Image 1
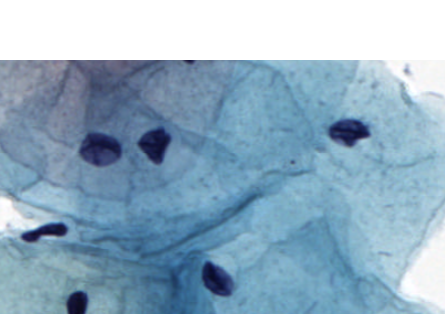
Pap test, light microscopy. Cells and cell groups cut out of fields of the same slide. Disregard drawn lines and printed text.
Seen here: intermediate squamous cell(s) (category: normal cellular component).
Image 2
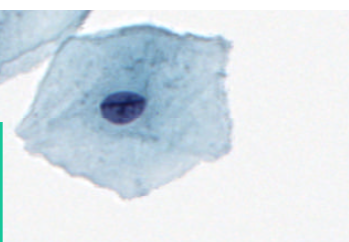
This shows intermediate squamous cell(s).
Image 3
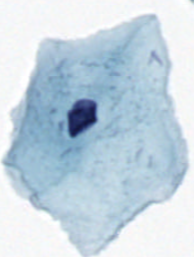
This shows intermediate squamous cell(s).
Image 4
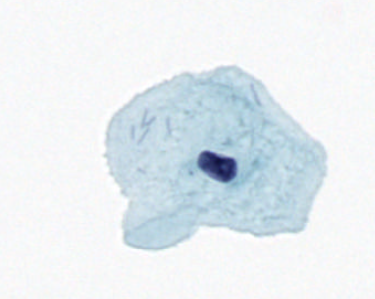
Seen here: intermediate squamous cell(s) (category: normal cellular component).
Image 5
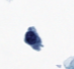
Interpretation: atypical squamous cells, cannot exclude HSIL (ASC-H).
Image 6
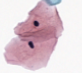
Read as superficial squamous cell(s).
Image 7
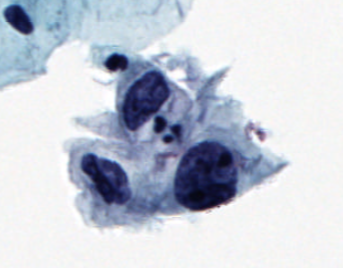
Interpretation: atypical squamous cells, cannot exclude HSIL (ASC-H).
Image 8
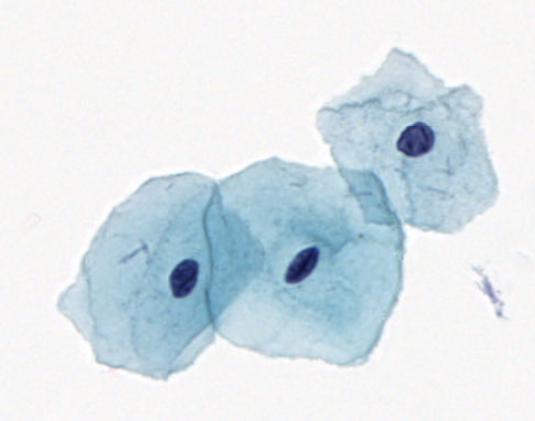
Intermediate squamous cell(s). Category: normal cellular component.